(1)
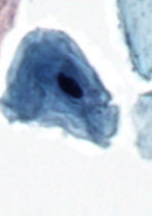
Pap test, light microscopy.
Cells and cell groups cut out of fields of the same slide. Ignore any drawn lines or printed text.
Finding: intermediate squamous cell(s)
Category: normal cellular component
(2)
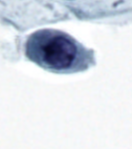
Finding: squamous metaplasia
Category: non-neoplastic finding
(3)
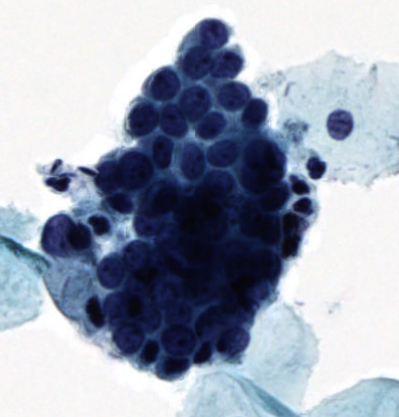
Finding: endocervical cell(s)
Category: normal cellular component
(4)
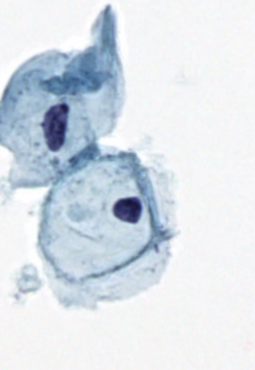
Finding: intermediate squamous cell(s)
Category: normal cellular component
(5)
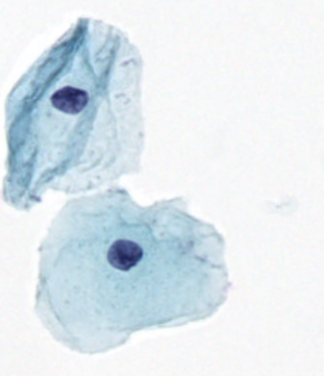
Finding: intermediate squamous cell(s)
Category: normal cellular component